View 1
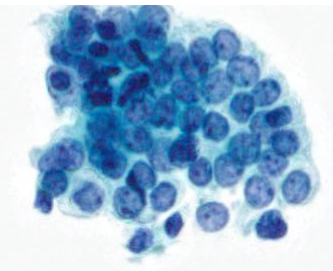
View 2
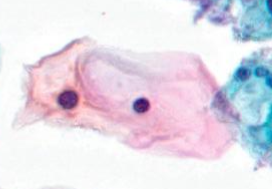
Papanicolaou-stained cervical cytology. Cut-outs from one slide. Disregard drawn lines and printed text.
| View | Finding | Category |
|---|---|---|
| 1 | high-grade squamous intraepithelial lesion (HSIL) | epithelial cell abnormality, squamous |
| 2 | superficial squamous cell(s) | normal cellular component |